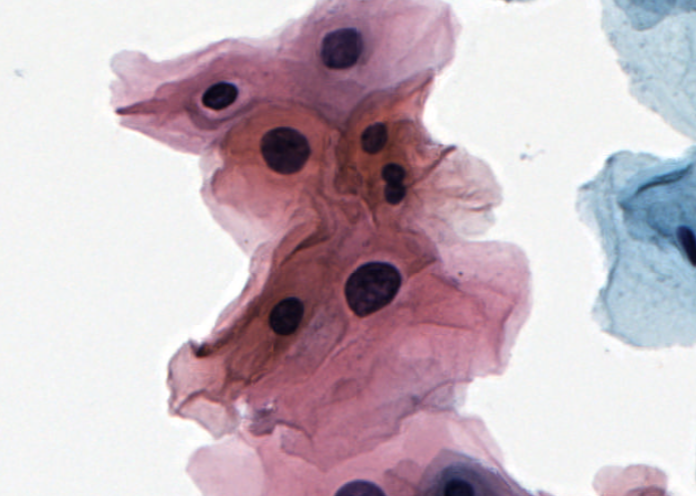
Cervical Pap test under the microscope.
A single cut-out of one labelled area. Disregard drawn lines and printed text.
This shows ASC-US.